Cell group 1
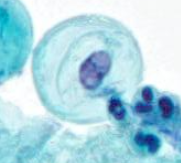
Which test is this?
Cervical Pap test under the microscope.
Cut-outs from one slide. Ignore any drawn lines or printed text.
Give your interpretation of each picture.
Squamous metaplasia. Category: non-neoplastic finding.
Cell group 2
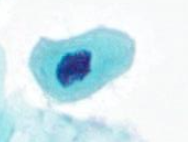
Atypical squamous cells of undetermined significance (ASC-US).
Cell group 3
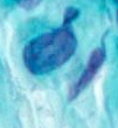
This shows LSIL.
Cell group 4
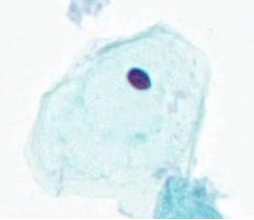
Superficial squamous cell(s).
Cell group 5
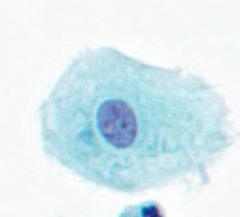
Intermediate squamous cell(s). Category: normal cellular component.
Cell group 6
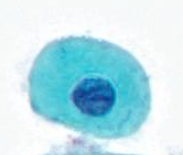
Atypical squamous cells, cannot exclude HSIL (ASC-H).